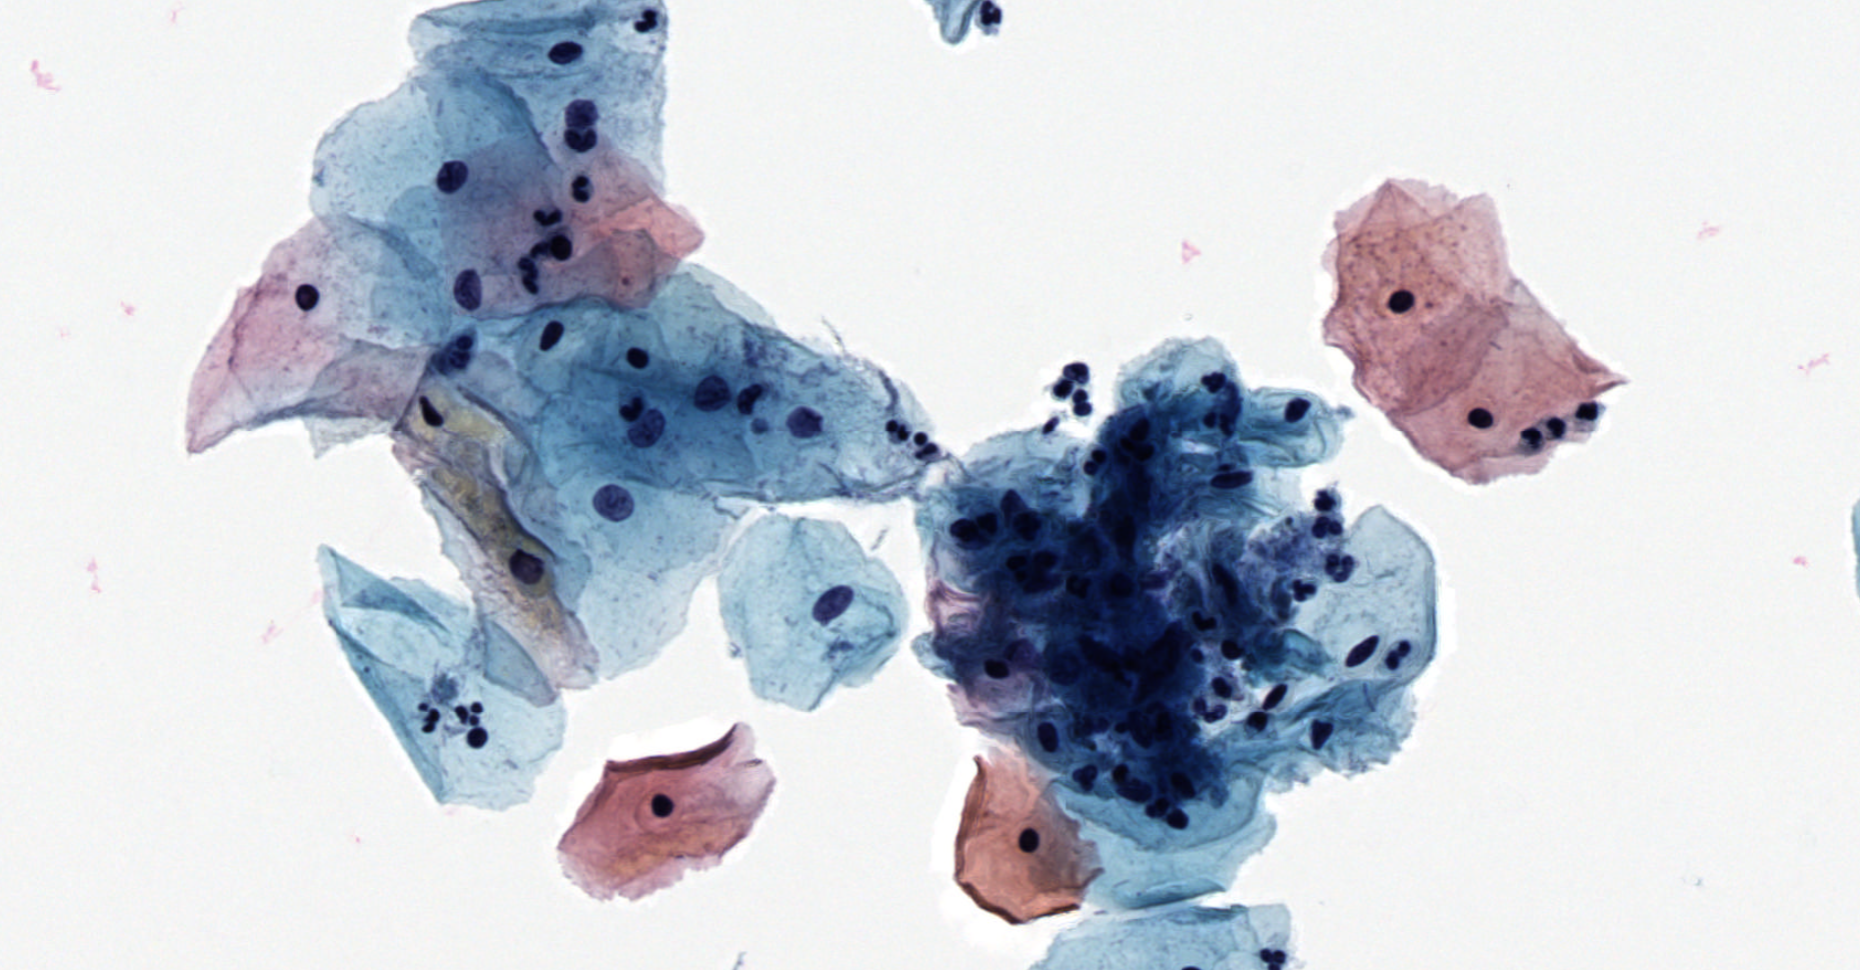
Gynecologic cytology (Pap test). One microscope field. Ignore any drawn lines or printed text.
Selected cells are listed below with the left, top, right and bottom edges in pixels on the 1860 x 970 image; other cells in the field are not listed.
- left=249, top=0, right=697, bottom=305: intermediate squamous cell(s)
- left=323, top=396, right=684, bottom=665: intermediate squamous cell(s)
- left=511, top=705, right=830, bottom=947: superficial squamous cell(s)
- left=699, top=482, right=951, bottom=711: intermediate squamous cell(s)
- left=900, top=731, right=1117, bottom=970: superficial squamous cell(s)
- left=1289, top=136, right=1681, bottom=510: superficial squamous cell(s)